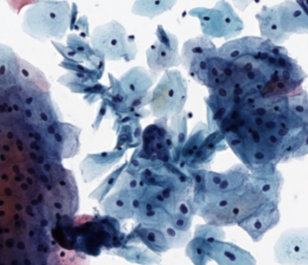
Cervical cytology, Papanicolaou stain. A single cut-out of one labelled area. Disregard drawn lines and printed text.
Interpretation: Candida spp.